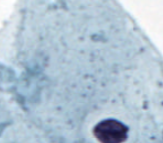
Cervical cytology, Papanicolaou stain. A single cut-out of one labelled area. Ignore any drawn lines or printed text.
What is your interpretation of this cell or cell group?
Read as intermediate squamous cell(s).